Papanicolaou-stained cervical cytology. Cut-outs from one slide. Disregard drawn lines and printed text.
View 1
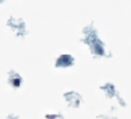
Finding: Trichomonas vaginalis
Category: organism
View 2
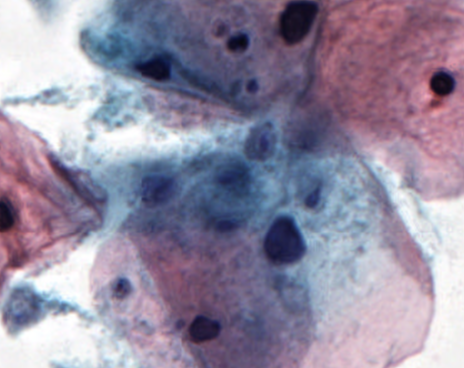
Finding: Trichomonas vaginalis
Category: organism
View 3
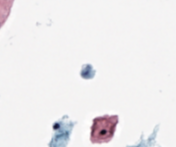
Finding: Trichomonas vaginalis
Category: organism
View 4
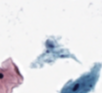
Finding: Trichomonas vaginalis
Category: organism
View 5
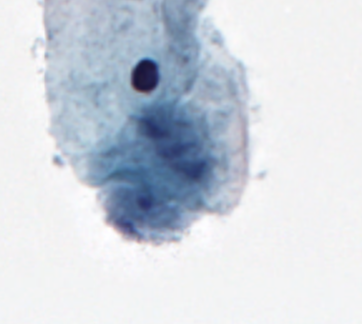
Finding: Trichomonas vaginalis
Category: organism
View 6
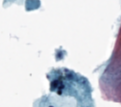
Finding: Trichomonas vaginalis
Category: organism
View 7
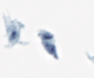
Finding: Trichomonas vaginalis
Category: organism
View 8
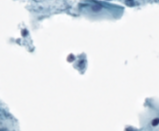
Finding: Trichomonas vaginalis
Category: organism